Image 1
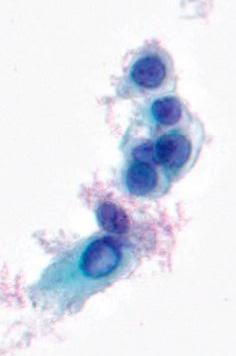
Cervical Pap test under the microscope.
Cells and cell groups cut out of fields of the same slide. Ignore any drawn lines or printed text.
This shows high-grade squamous intraepithelial lesion (HSIL).
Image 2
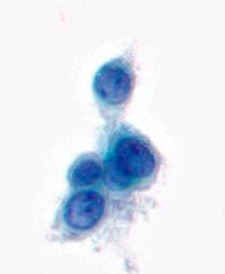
The finding here is high-grade squamous intraepithelial lesion (HSIL).
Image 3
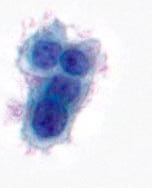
Interpretation: high-grade squamous intraepithelial lesion (HSIL).
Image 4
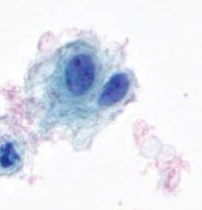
Interpretation: high-grade squamous intraepithelial lesion (HSIL).
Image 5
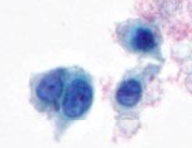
Seen here: high-grade squamous intraepithelial lesion (HSIL) (category: epithelial cell abnormality, squamous).